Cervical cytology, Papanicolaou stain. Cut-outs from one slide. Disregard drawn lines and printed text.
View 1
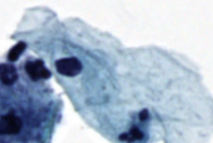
{"finding": "superficial squamous cell(s)", "category": "normal cellular component"}
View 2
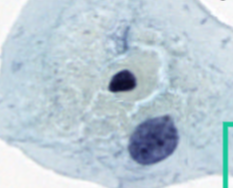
{"finding": "superficial squamous cell(s)", "category": "normal cellular component"}